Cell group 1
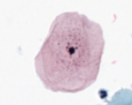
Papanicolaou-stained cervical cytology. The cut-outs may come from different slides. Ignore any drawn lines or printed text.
This shows superficial squamous cell(s).
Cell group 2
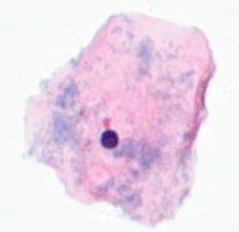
Seen here: superficial squamous cell(s) (category: normal cellular component).